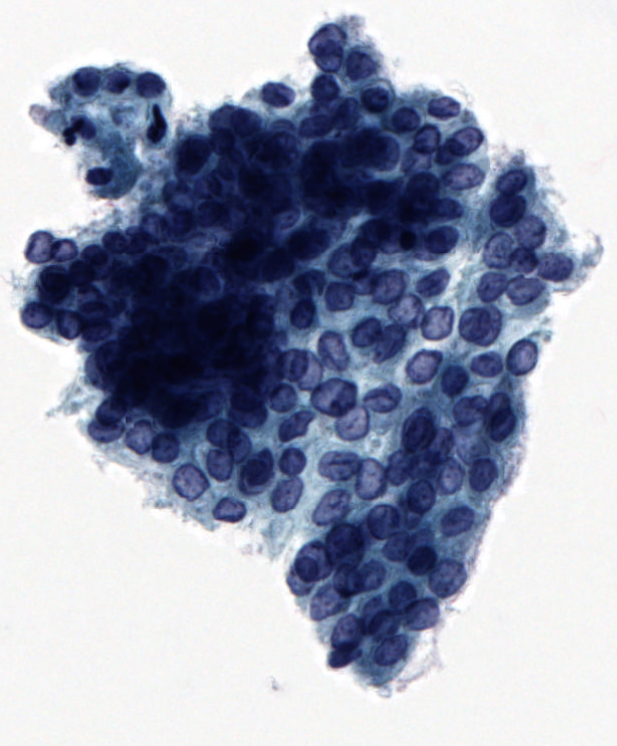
Pap test, light microscopy.
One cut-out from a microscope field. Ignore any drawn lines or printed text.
Interpretation: high-grade squamous intraepithelial lesion (HSIL).